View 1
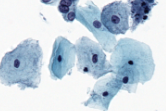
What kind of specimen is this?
Cervical Pap test under the microscope.
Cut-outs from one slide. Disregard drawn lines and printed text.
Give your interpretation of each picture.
The finding here is intermediate squamous cell(s).
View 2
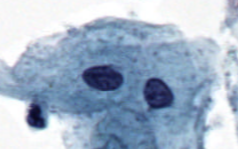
Interpretation: intermediate squamous cell(s).